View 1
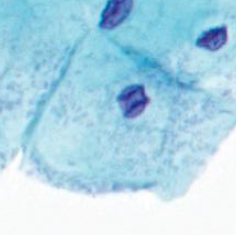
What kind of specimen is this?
Gynecologic cytology (Pap test).
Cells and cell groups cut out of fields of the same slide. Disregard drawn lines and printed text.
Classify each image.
Interpretation: shift in flora suggestive of bacterial vaginosis.
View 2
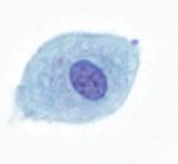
This shows squamous metaplasia.